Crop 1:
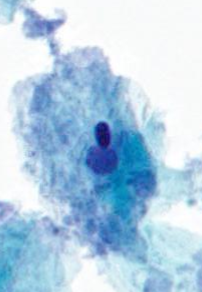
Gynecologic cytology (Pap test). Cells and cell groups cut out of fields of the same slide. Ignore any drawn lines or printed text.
Interpretation: Gardnerella vaginalis (shift in flora suggestive of bacterial vaginosis).
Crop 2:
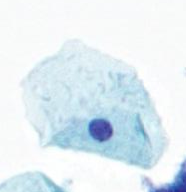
The finding here is intermediate squamous cell(s).
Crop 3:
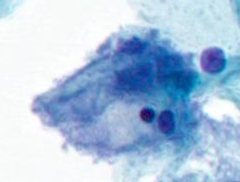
Interpretation: Gardnerella vaginalis (shift in flora suggestive of bacterial vaginosis).